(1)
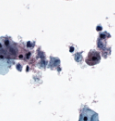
Papanicolaou-stained cervical cytology.
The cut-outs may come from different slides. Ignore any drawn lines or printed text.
Finding: Trichomonas vaginalis
Category: organism
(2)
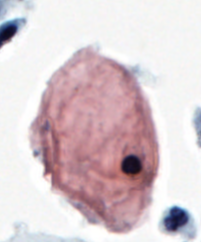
Finding: superficial squamous cell(s)
Category: normal cellular component
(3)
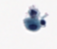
Finding: basal cell(s)
Category: normal cellular component
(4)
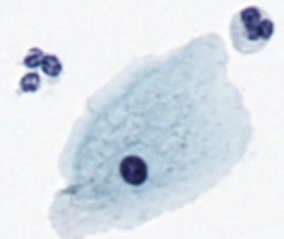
Finding: superficial squamous cell(s)
Category: normal cellular component